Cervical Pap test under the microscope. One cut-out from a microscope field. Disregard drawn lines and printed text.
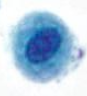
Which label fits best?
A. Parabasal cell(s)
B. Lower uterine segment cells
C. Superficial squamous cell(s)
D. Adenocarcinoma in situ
A. Parabasal cell(s)